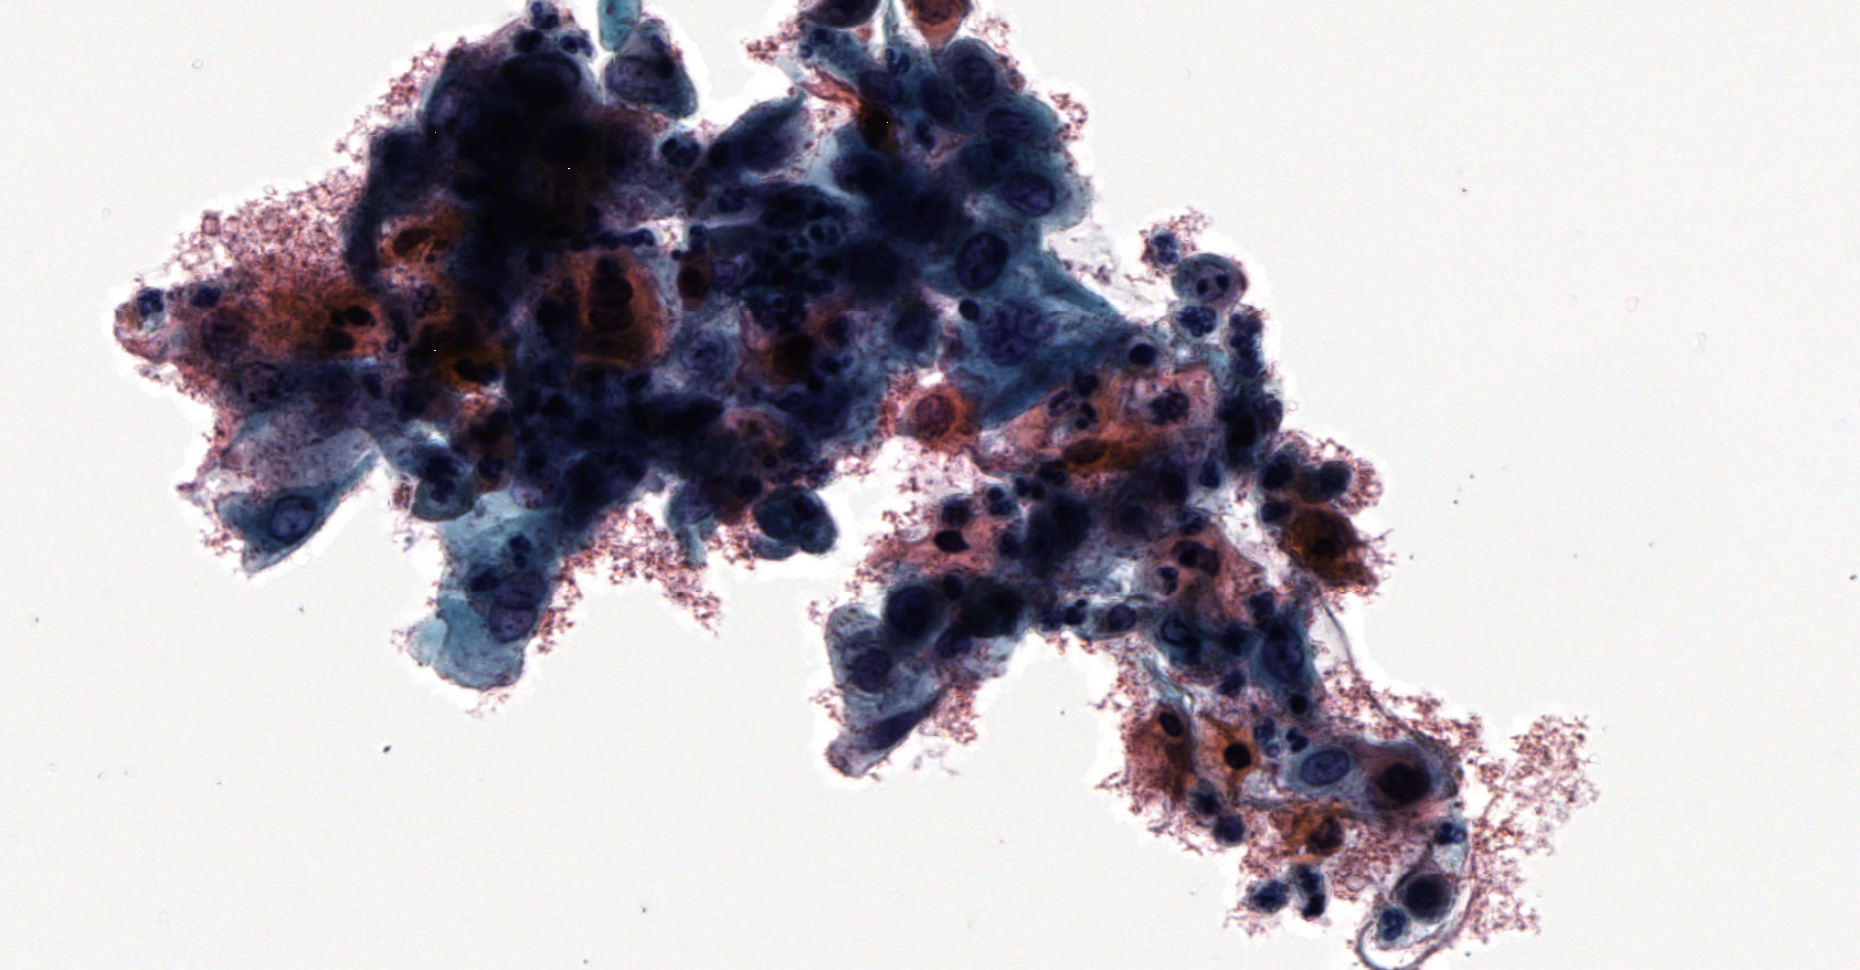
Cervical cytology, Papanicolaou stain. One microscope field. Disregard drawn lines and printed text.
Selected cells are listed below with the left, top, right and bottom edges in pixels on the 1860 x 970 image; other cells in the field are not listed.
1. Squamous cell carcinoma: left=801, top=466, right=1265, bottom=871